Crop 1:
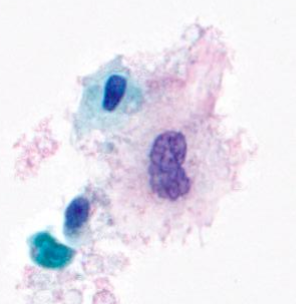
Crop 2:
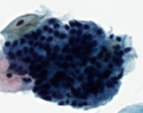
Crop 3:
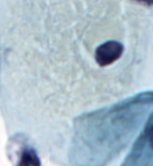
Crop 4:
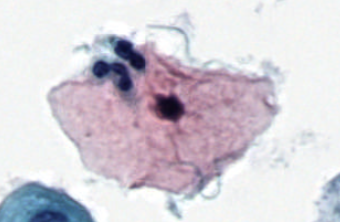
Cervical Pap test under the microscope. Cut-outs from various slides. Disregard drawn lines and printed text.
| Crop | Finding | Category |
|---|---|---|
| 1 | squamous cell carcinoma | epithelial cell abnormality, squamous |
| 2 | endocervical glandular cell(s) | normal cellular component |
| 3 | superficial squamous cell(s) | normal cellular component |
| 4 | superficial squamous cell(s) | normal cellular component |